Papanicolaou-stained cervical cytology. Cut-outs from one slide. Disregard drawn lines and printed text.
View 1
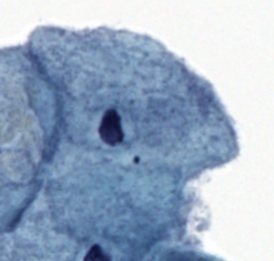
{"finding": "superficial squamous cell(s)", "category": "normal cellular component"}
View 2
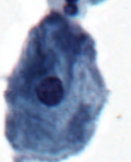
{"finding": "Gardnerella vaginalis", "category": "organism"}
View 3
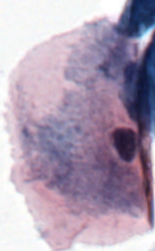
{"finding": "superficial squamous cell(s)", "category": "normal cellular component"}
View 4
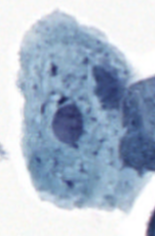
{"finding": "intermediate squamous cell(s)", "category": "normal cellular component"}
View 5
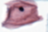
{"finding": "superficial squamous cell(s)", "category": "normal cellular component"}